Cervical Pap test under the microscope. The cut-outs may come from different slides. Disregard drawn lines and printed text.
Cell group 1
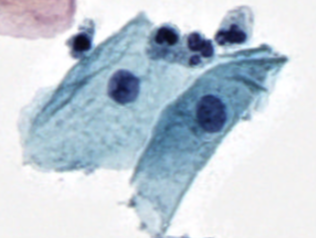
Finding: intermediate squamous cell(s)
Category: normal cellular component
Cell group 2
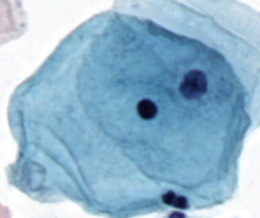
Finding: superficial squamous cell(s)
Category: normal cellular component
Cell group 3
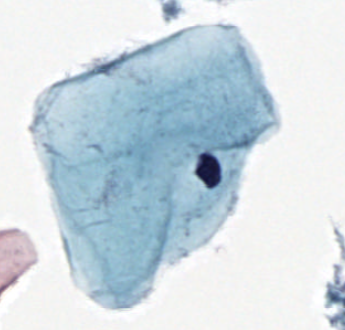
Finding: superficial squamous cell(s)
Category: normal cellular component